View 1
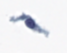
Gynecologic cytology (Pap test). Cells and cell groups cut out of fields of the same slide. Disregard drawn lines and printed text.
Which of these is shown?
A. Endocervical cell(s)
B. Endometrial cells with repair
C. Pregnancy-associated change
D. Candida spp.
A. Endocervical cell(s)
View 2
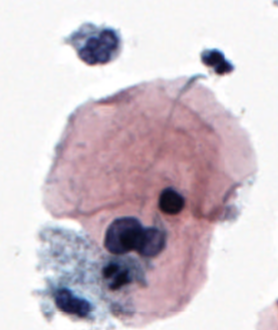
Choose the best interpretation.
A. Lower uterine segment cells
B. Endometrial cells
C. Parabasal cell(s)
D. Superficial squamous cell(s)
D. Superficial squamous cell(s)
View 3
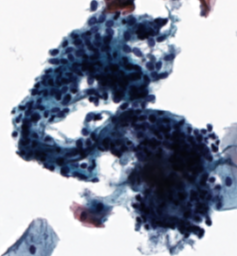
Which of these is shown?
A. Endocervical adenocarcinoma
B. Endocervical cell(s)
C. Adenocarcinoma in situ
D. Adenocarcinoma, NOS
B. Endocervical cell(s)